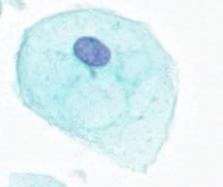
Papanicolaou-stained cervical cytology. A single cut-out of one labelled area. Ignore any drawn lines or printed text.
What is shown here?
Intermediate squamous cell(s).